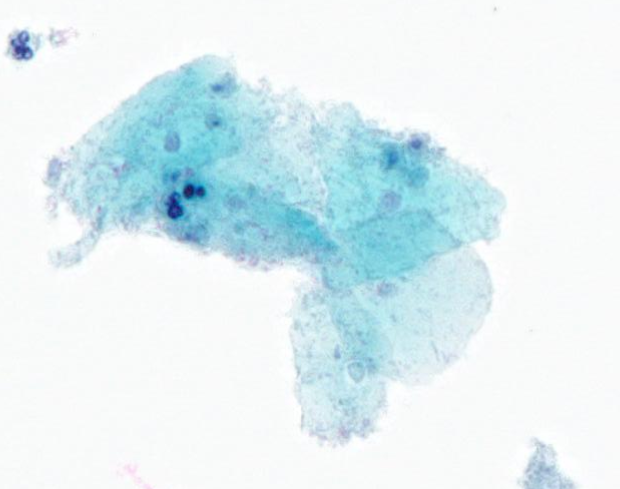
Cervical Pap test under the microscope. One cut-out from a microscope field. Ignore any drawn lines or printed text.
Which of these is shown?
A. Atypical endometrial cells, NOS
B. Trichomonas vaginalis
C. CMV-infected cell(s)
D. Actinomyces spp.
B. Trichomonas vaginalis